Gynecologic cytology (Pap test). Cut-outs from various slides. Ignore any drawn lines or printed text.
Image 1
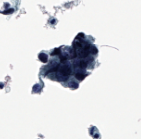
High-grade squamous intraepithelial lesion (HSIL).
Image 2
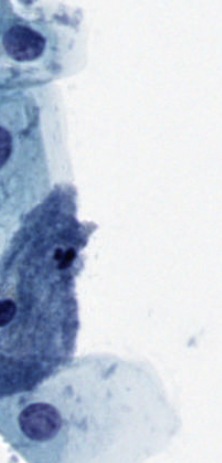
Seen here: shift in flora suggestive of bacterial vaginosis (category: organism).
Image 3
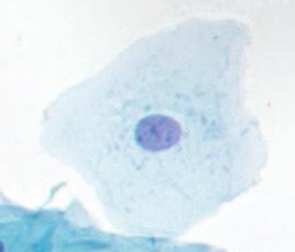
Interpretation: intermediate squamous cell(s).